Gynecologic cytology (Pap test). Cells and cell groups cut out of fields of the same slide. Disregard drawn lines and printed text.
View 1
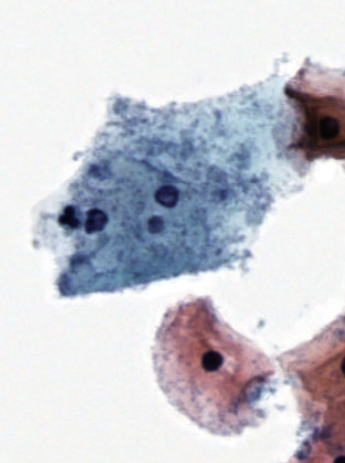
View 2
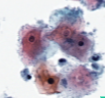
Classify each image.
View 1: Gardnerella vaginalis (shift in flora suggestive of bacterial vaginosis)
View 2: Gardnerella vaginalis (shift in flora suggestive of bacterial vaginosis)